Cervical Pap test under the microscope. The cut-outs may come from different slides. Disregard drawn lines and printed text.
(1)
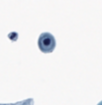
Finding: squamous metaplasia
Category: non-neoplastic finding
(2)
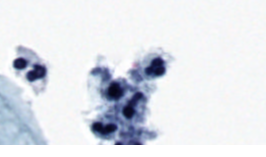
Finding: polymorphonuclear neutrophil(s)
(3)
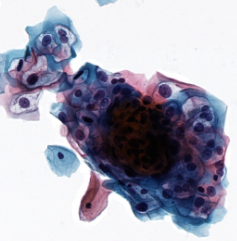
Finding: LSIL
Category: epithelial cell abnormality, squamous
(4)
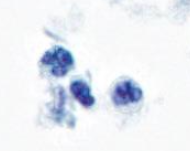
Finding: polymorphonuclear neutrophil(s)
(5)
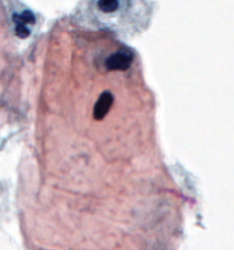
Finding: superficial squamous cell(s)
Category: normal cellular component
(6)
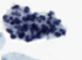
Finding: polymorphonuclear neutrophil(s)
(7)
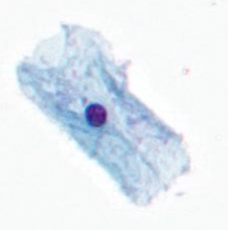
Finding: superficial squamous cell(s)
Category: normal cellular component
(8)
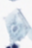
Finding: squamous cell(s) with a perinuclear halo